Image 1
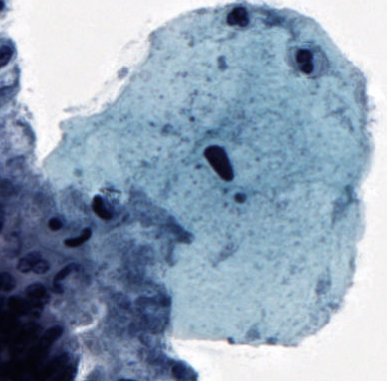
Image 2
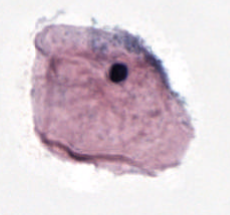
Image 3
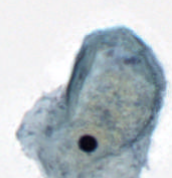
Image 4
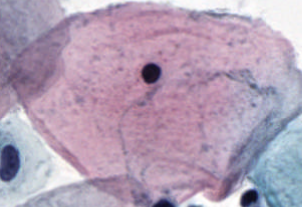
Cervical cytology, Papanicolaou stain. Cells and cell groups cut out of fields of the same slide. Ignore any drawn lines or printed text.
Image 1: superficial squamous cell(s)
Image 2: superficial squamous cell(s)
Image 3: superficial squamous cell(s)
Image 4: superficial squamous cell(s)